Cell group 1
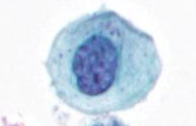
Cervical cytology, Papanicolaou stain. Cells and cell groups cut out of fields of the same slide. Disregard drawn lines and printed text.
{"finding": "ASC-H", "category": "epithelial cell abnormality, squamous"}
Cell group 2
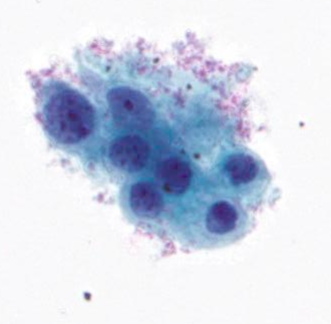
{"finding": "ASC-H", "category": "epithelial cell abnormality, squamous"}
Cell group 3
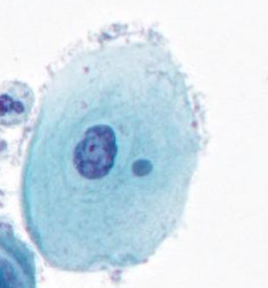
{"finding": "ASC-US", "category": "epithelial cell abnormality, squamous"}
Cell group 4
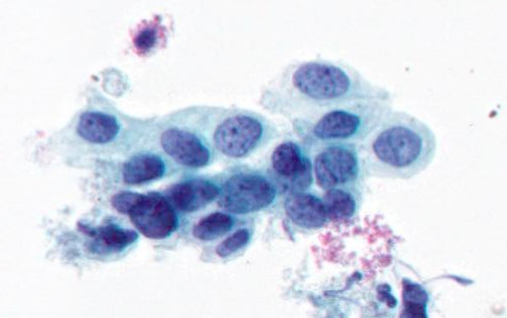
{"finding": "HSIL", "category": "epithelial cell abnormality, squamous"}